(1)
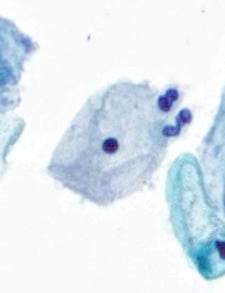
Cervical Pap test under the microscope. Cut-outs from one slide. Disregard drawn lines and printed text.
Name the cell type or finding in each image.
Seen here: superficial squamous cell(s) (category: normal cellular component).
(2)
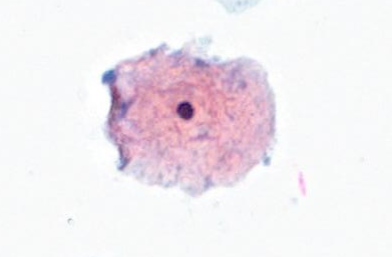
The finding here is superficial squamous cell(s).
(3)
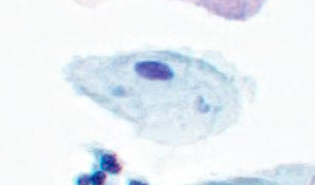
This shows intermediate squamous cell(s).
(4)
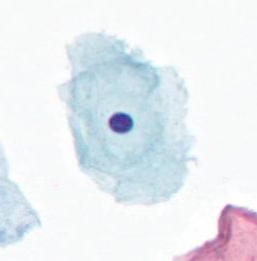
Read as superficial squamous cell(s).